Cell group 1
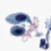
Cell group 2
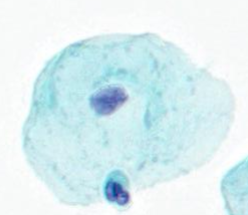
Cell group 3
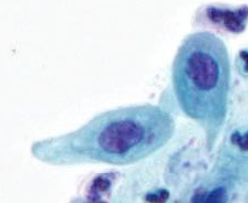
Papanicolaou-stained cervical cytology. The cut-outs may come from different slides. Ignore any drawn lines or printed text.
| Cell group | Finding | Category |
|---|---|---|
| 1 | squamous metaplasia | non-neoplastic finding |
| 2 | intermediate squamous cell(s) | normal cellular component |
| 3 | ASC-H | epithelial cell abnormality, squamous |